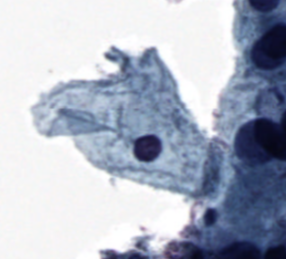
Cervical Pap test under the microscope.
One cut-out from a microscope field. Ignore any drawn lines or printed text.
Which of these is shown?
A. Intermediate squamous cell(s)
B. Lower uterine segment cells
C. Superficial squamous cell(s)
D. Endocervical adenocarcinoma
C. Superficial squamous cell(s)